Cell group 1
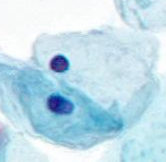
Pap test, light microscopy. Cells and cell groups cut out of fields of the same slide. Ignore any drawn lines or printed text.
Seen here: superficial squamous cell(s) (category: normal cellular component).
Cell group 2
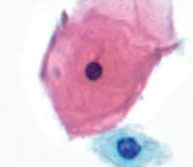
Seen here: superficial squamous cell(s) (category: normal cellular component).
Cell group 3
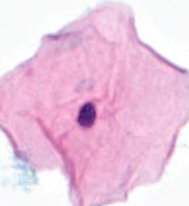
This shows superficial squamous cell(s).
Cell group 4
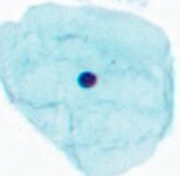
Superficial squamous cell(s). Category: normal cellular component.
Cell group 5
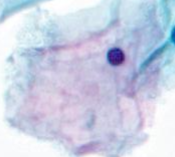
Interpretation: superficial squamous cell(s).
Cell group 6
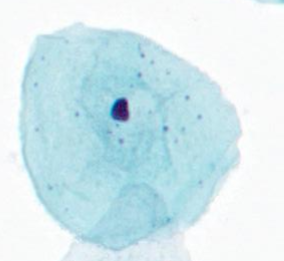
Interpretation: superficial squamous cell(s).
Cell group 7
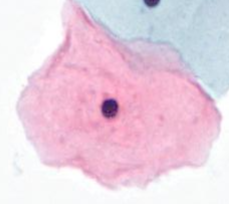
Read as superficial squamous cell(s).
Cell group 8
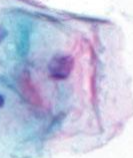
This shows superficial squamous cell(s).